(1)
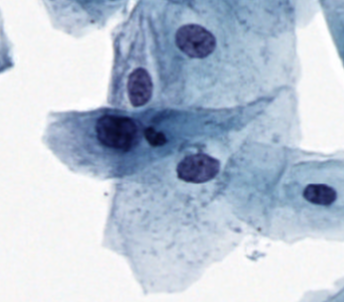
Pap test, light microscopy.
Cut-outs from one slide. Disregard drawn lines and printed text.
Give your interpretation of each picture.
The finding here is intermediate squamous cell(s).
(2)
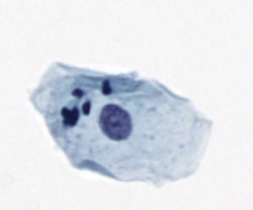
Intermediate squamous cell(s).
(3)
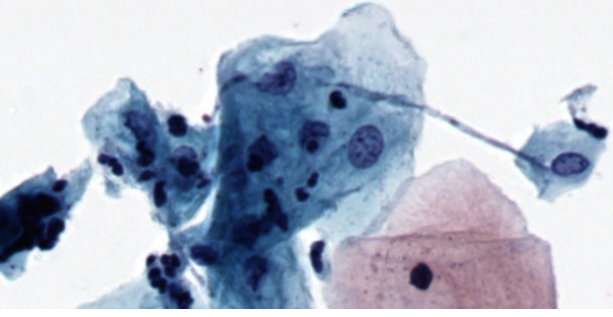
This shows fungal organisms morphologically consistent with Candida spp.
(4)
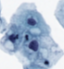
Interpretation: intermediate squamous cell(s).